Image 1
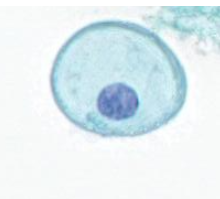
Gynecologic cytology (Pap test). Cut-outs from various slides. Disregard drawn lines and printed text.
Squamous metaplasia.
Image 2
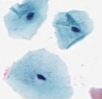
This shows intermediate squamous cell(s).
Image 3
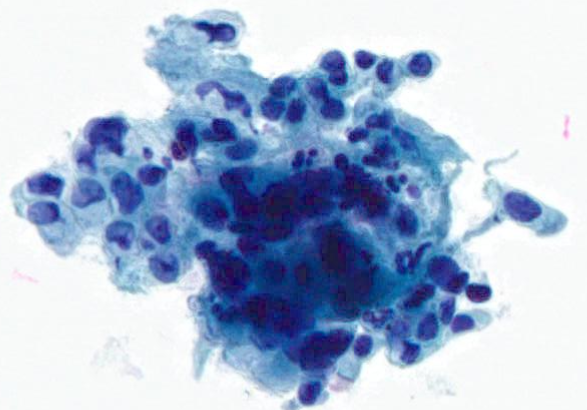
Interpretation: atypical endocervical cells, favor neoplastic.